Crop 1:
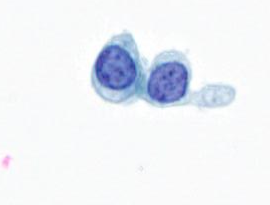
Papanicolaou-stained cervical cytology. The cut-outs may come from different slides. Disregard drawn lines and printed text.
Finding: HSIL
Category: epithelial cell abnormality, squamous
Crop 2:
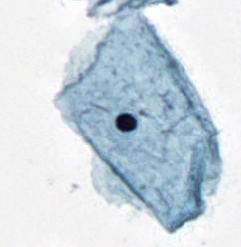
Finding: superficial squamous cell(s)
Category: normal cellular component